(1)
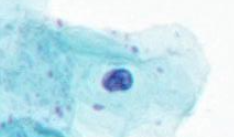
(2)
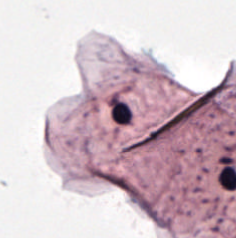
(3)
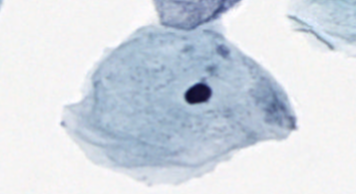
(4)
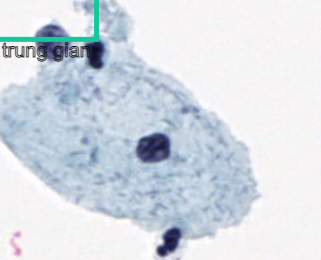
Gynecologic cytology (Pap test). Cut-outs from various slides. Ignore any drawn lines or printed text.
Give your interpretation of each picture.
Image 1: superficial squamous cell(s)
Image 2: superficial squamous cell(s)
Image 3: superficial squamous cell(s)
Image 4: intermediate squamous cell(s)